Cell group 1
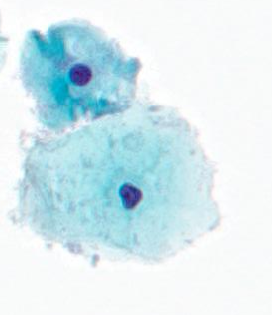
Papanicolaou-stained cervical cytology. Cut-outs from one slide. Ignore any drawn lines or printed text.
{"finding": "intermediate squamous cell(s)", "category": "normal cellular component"}
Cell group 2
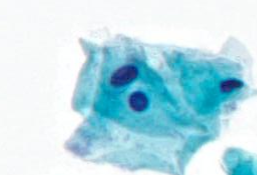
{"finding": "intermediate squamous cell(s)", "category": "normal cellular component"}
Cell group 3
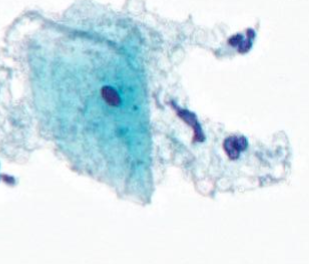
{"finding": "superficial squamous cell(s)", "category": "normal cellular component"}